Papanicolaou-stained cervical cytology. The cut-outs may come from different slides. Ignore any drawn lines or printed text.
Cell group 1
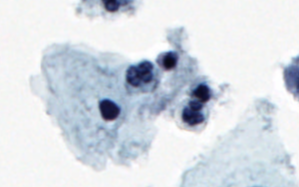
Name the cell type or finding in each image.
The finding here is intermediate squamous cell(s).
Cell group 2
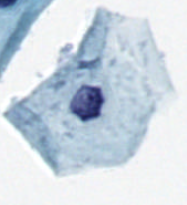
Intermediate squamous cell(s).
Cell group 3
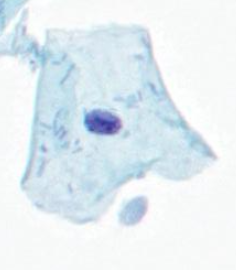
Interpretation: intermediate squamous cell(s).
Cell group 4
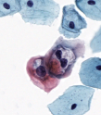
The finding here is low-grade squamous intraepithelial lesion (LSIL).